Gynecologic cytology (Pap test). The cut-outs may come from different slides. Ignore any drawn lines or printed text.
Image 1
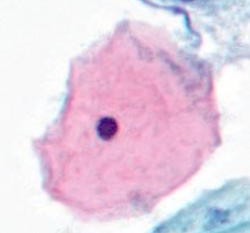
This shows superficial squamous cell(s).
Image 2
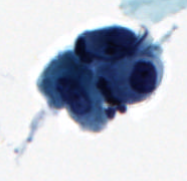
The finding here is parabasal cell(s).
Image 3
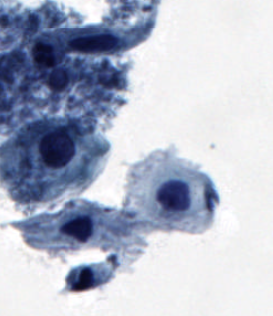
This shows parabasal cell(s).
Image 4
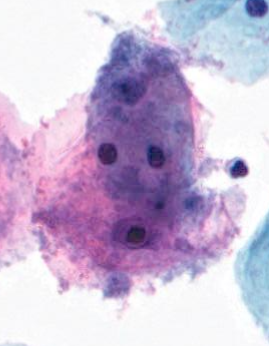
This shows Gardnerella vaginalis (shift in flora suggestive of bacterial vaginosis).
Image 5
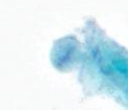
The finding here is Trichomonas vaginalis.
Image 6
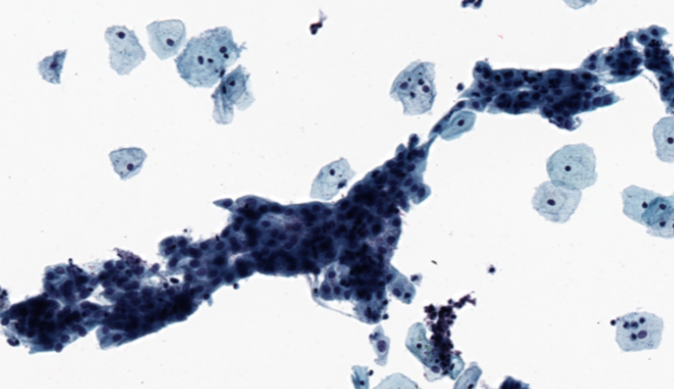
Interpretation: endocervical glandular cell(s).
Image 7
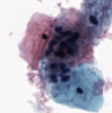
Gardnerella vaginalis (shift in flora suggestive of bacterial vaginosis).
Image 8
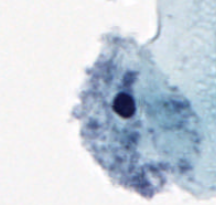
Gardnerella vaginalis (shift in flora suggestive of bacterial vaginosis). Category: organism.